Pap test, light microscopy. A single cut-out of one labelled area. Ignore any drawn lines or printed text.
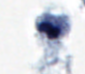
Read as neutrophil(s).